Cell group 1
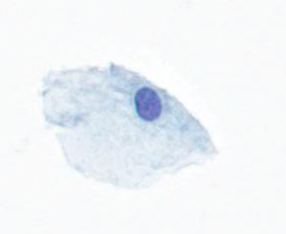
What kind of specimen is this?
Cervical cytology, Papanicolaou stain.
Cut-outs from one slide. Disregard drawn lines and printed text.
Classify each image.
Intermediate squamous cell(s). Category: normal cellular component.
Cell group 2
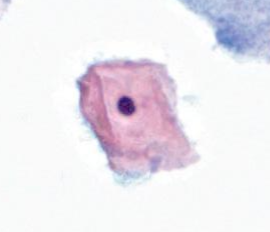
Superficial squamous cell(s). Category: normal cellular component.
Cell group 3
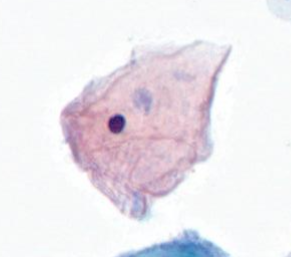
Seen here: superficial squamous cell(s) (category: normal cellular component).
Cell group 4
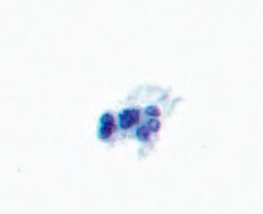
This shows polymorphonuclear neutrophil(s).